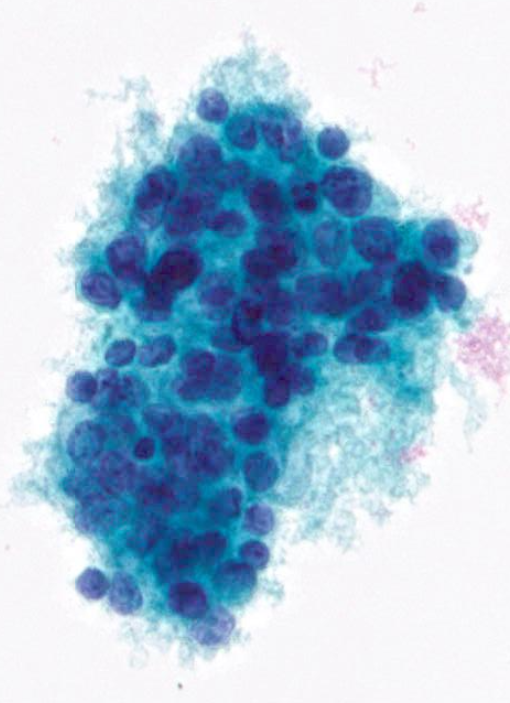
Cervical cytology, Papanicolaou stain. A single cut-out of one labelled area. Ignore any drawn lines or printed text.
Interpretation: atypical endocervical cells, not otherwise specified.